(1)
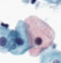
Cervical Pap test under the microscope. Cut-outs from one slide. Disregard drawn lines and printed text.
Seen here: superficial squamous cell(s) (category: normal cellular component).
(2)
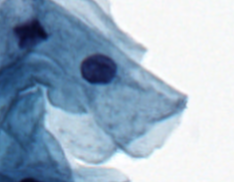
The finding here is superficial squamous cell(s).
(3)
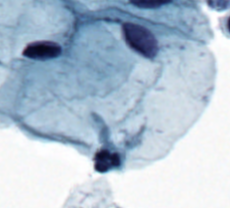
Seen here: superficial squamous cell(s) (category: normal cellular component).